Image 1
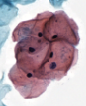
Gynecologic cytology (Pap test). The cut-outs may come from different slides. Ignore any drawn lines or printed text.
Interpretation: superficial squamous cell(s).
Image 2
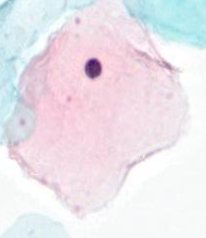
Superficial squamous cell(s).
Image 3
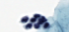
This shows neutrophil(s).
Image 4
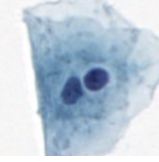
This shows intermediate squamous cell(s).
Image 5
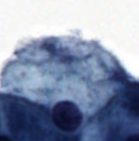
Intermediate squamous cell(s). Category: normal cellular component.
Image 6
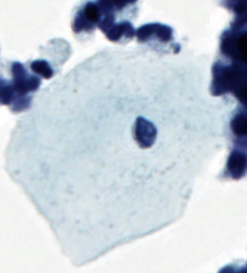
Superficial squamous cell(s).